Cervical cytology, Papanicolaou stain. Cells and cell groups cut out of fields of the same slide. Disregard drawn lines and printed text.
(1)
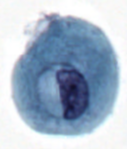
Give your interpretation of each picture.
Seen here: intermediate squamous cell(s) (category: normal cellular component).
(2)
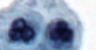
Polymorphonuclear neutrophil(s).
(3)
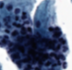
Read as polymorphonuclear neutrophil(s).
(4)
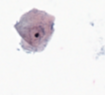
Read as superficial squamous cell(s).
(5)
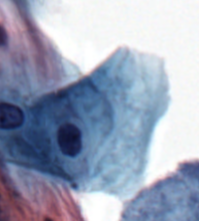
Read as intermediate squamous cell(s).